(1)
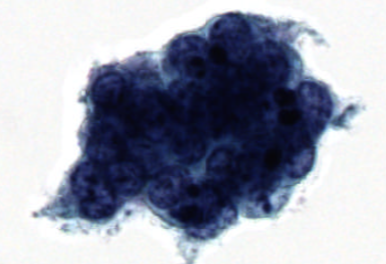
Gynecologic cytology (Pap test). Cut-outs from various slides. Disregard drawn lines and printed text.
Atypical glandular cells, favor neoplastic.
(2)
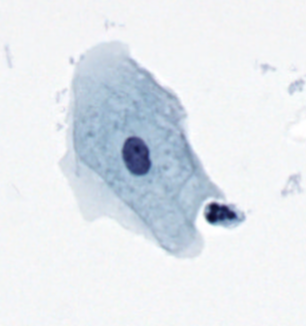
This shows intermediate squamous cell(s).